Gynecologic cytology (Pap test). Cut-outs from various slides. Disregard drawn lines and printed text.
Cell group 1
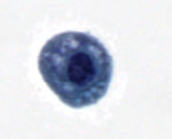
Finding: parabasal cell(s)
Category: normal cellular component
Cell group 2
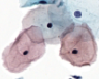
Finding: superficial squamous cell(s)
Category: normal cellular component
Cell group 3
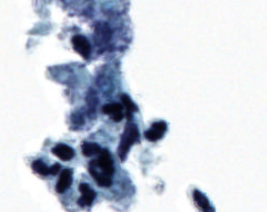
Finding: polymorphonuclear neutrophil(s)